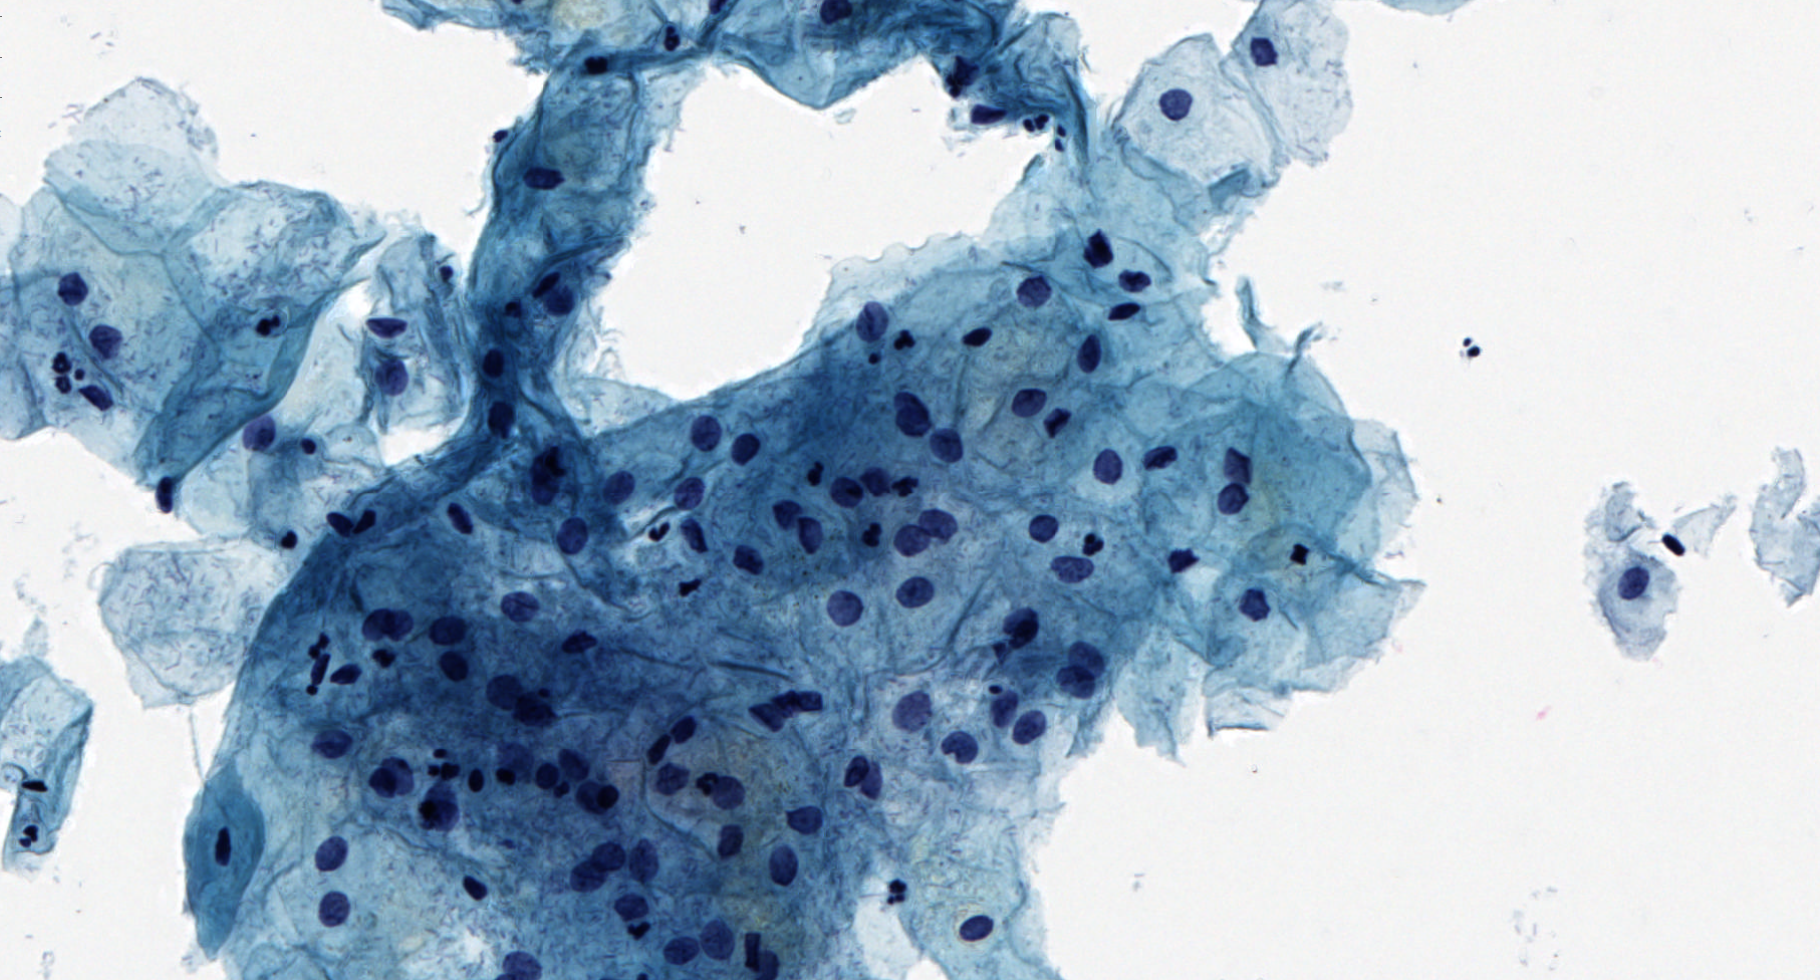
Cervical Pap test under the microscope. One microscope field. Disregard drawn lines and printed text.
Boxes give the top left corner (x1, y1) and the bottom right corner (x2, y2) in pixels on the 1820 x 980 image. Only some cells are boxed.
1. Intermediate squamous cell(s): x1=1106, y1=0, x2=1385, y2=257
2. Intermediate squamous cell(s): x1=1565, y1=447, x2=1729, y2=704
3. Atypical squamous cells of undetermined significance (ASC-US): x1=1574, y1=502, x2=1685, y2=676